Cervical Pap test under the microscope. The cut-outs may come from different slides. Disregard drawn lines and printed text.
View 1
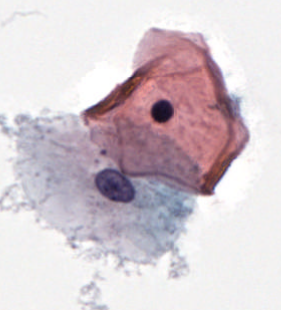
Finding: superficial squamous cell(s)
Category: normal cellular component
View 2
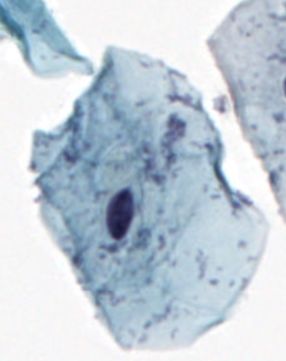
Finding: superficial squamous cell(s)
Category: normal cellular component
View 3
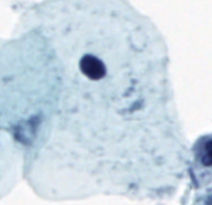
Finding: superficial squamous cell(s)
Category: normal cellular component
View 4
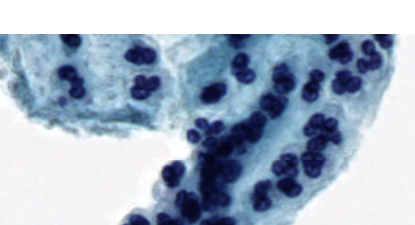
Finding: polymorphonuclear neutrophil(s)
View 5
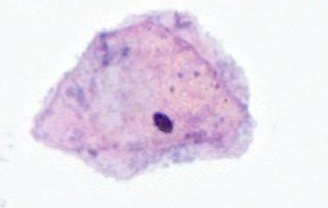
Finding: superficial squamous cell(s)
Category: normal cellular component
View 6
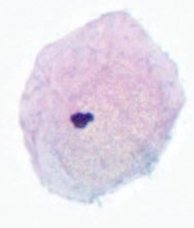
Finding: superficial squamous cell(s)
Category: normal cellular component